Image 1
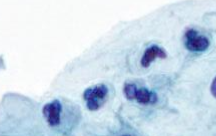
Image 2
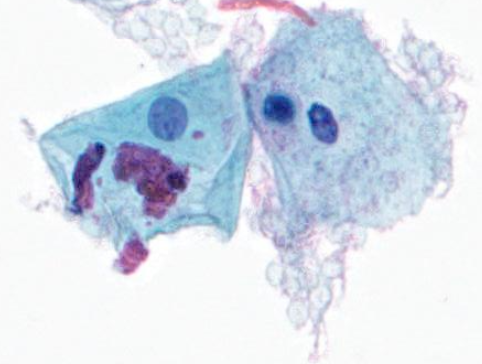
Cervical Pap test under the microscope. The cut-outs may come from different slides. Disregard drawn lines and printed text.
Image 1: neutrophil(s)
Image 2: intermediate squamous cell(s)